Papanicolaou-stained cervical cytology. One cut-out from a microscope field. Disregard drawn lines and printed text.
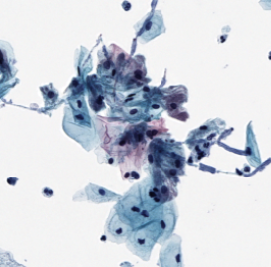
{"finding": "Candida spp.", "category": "organism"}